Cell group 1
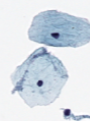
Gynecologic cytology (Pap test).
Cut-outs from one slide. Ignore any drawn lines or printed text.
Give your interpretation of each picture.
Seen here: intermediate squamous cell(s) (category: normal cellular component).
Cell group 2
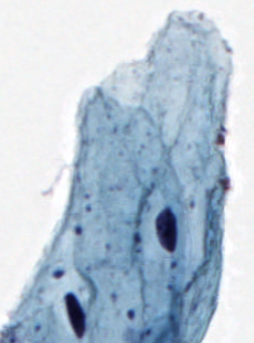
Intermediate squamous cell(s).
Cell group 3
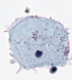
This shows intermediate squamous cell(s).
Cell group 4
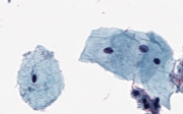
Intermediate squamous cell(s). Category: normal cellular component.
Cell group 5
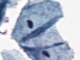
Seen here: intermediate squamous cell(s) (category: normal cellular component).
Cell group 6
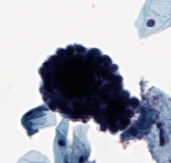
The finding here is endometrial cells.
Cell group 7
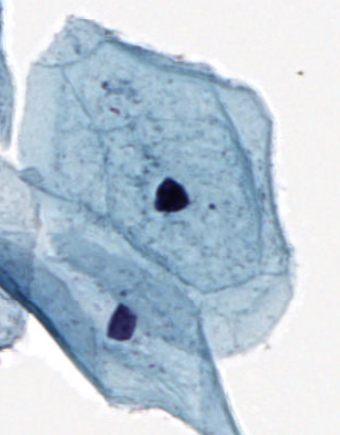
This shows intermediate squamous cell(s).
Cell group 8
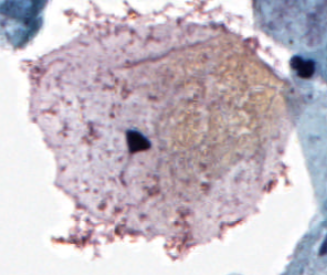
Read as superficial squamous cell(s).